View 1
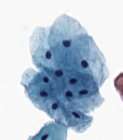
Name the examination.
Pap test, light microscopy.
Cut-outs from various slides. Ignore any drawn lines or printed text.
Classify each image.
Intermediate squamous cell(s).
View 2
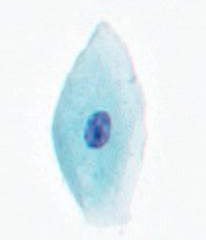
The finding here is squamous metaplasia.
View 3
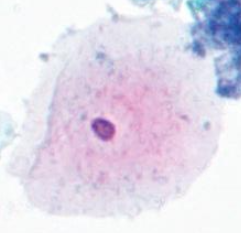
This shows shift in flora suggestive of bacterial vaginosis.
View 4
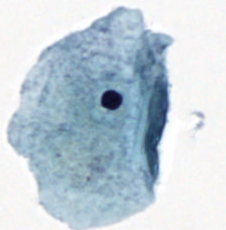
Read as superficial squamous cell(s).
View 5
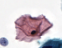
Superficial squamous cell(s).